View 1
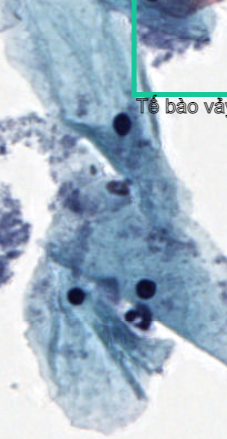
Papanicolaou-stained cervical cytology.
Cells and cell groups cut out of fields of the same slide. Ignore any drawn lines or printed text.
Finding: superficial squamous cell(s)
Category: normal cellular component
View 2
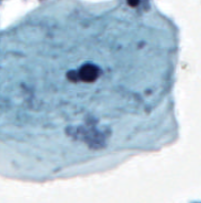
Finding: superficial squamous cell(s)
Category: normal cellular component
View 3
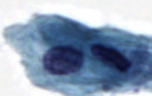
Finding: atypical squamous cells of undetermined significance (ASC-US)
Category: epithelial cell abnormality, squamous
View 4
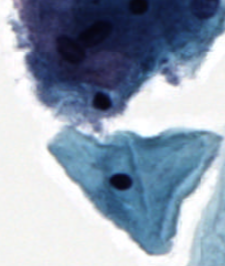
Finding: superficial squamous cell(s)
Category: normal cellular component
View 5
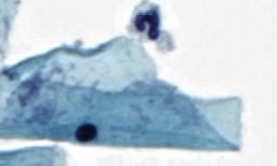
Finding: superficial squamous cell(s)
Category: normal cellular component